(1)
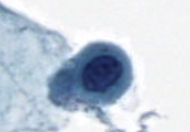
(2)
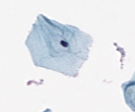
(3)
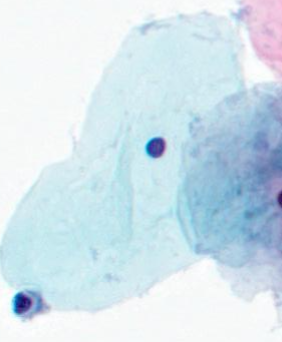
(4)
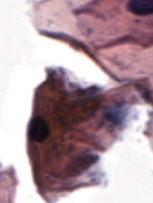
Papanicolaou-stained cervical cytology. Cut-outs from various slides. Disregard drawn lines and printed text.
Image 1: squamous metaplasia
Image 2: intermediate squamous cell(s)
Image 3: superficial squamous cell(s)
Image 4: superficial squamous cell(s)